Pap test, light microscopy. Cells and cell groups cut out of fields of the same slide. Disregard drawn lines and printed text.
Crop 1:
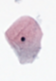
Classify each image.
Interpretation: superficial squamous cell(s).
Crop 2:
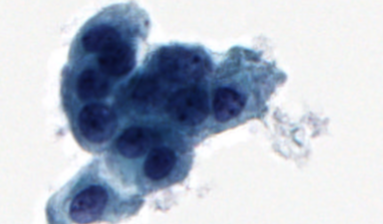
Seen here: endocervical glandular cell(s) (category: normal cellular component).
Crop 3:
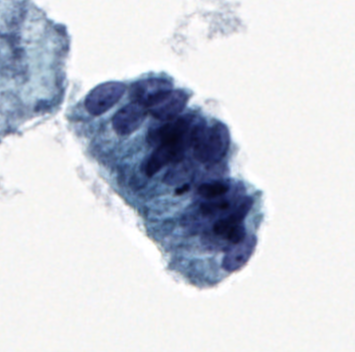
This shows endocervical glandular cell(s).
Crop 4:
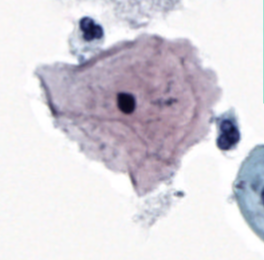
The finding here is superficial squamous cell(s).
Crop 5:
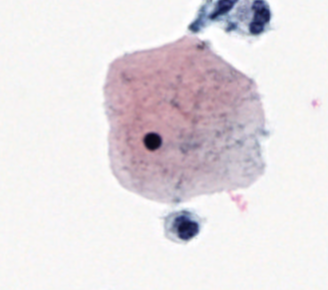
Seen here: superficial squamous cell(s) (category: normal cellular component).
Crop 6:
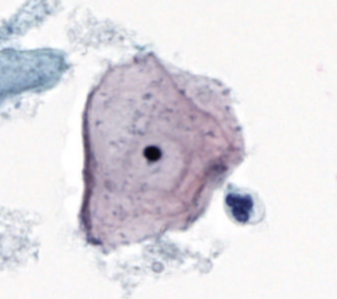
The finding here is superficial squamous cell(s).
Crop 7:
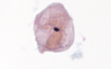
Superficial squamous cell(s).
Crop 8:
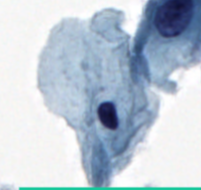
Intermediate squamous cell(s).